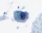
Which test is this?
Cervical cytology, Papanicolaou stain.
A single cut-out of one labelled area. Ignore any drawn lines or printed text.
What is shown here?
Parabasal cell(s). Category: normal cellular component.